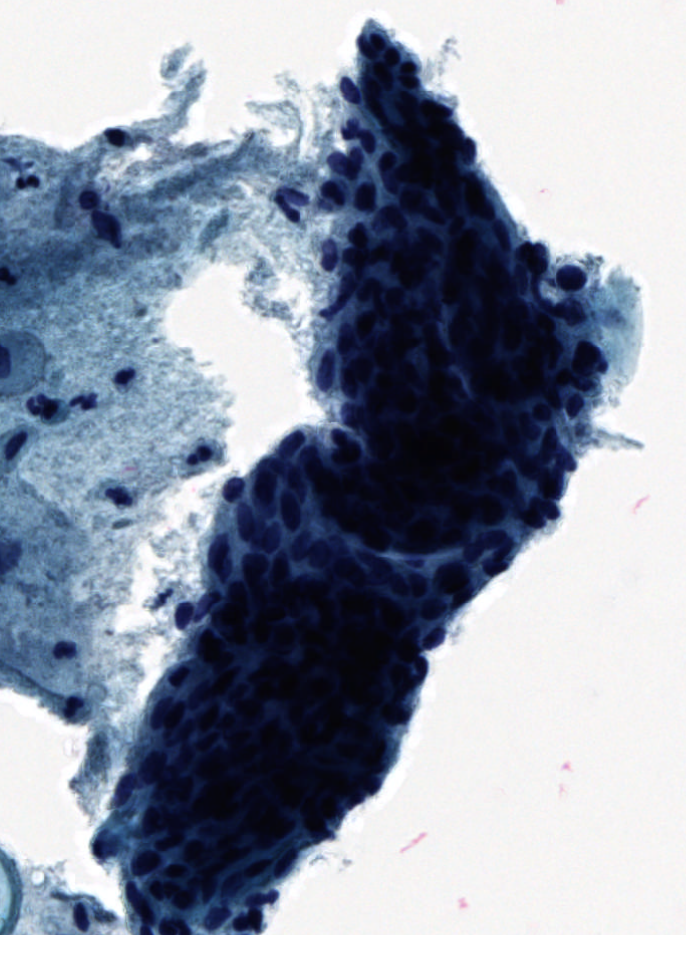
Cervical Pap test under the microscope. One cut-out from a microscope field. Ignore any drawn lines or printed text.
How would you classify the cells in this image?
The finding here is parabasal cell(s).